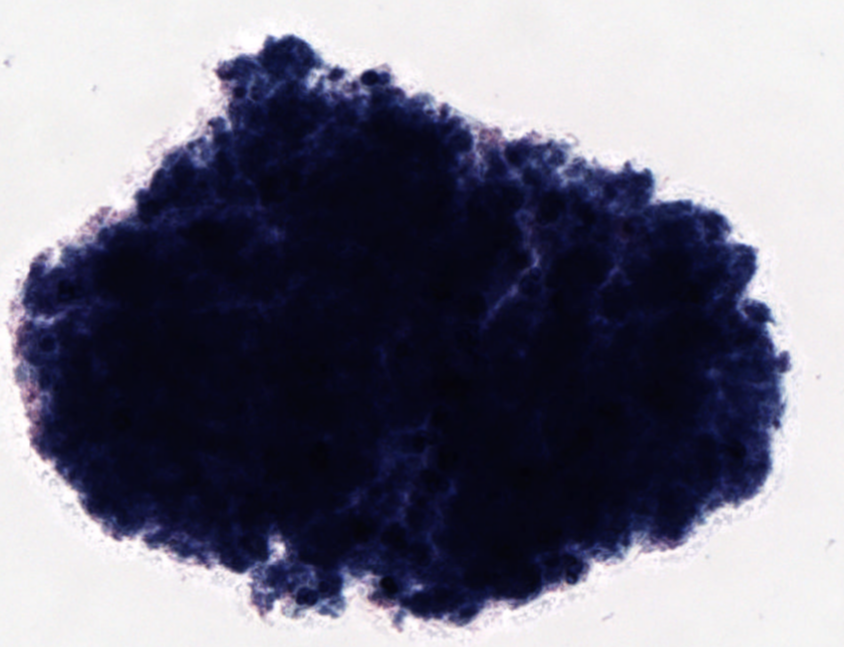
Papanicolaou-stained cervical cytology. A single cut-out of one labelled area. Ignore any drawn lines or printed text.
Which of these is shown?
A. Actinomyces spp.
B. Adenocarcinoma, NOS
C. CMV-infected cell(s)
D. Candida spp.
A. Actinomyces spp.